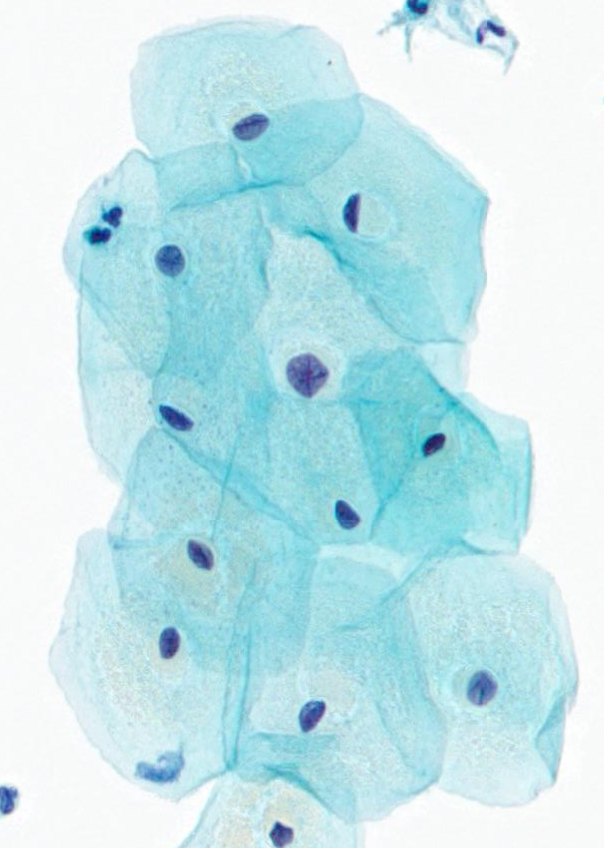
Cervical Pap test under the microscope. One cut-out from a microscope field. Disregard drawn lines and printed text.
Interpretation: intermediate squamous cell(s).